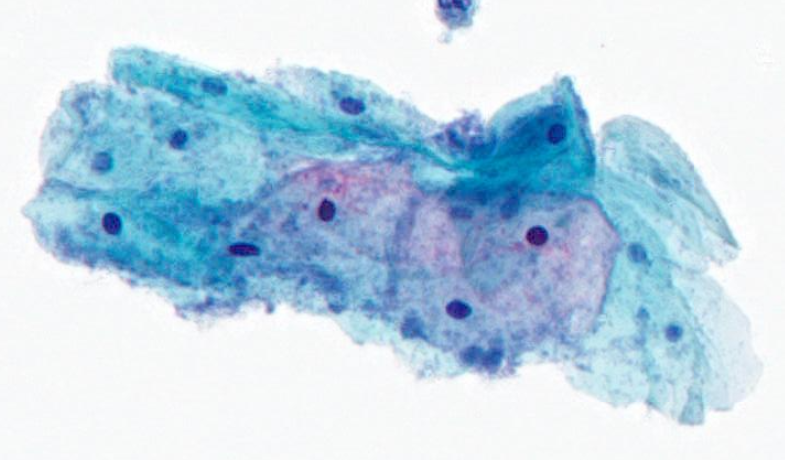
Gynecologic cytology (Pap test).
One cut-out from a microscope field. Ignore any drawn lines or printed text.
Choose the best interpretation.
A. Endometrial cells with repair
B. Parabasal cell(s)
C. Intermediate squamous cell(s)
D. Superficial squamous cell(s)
D. Superficial squamous cell(s)